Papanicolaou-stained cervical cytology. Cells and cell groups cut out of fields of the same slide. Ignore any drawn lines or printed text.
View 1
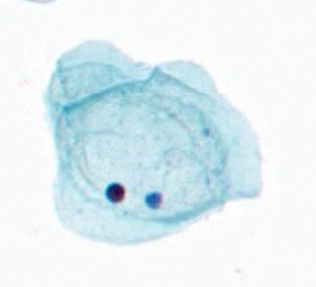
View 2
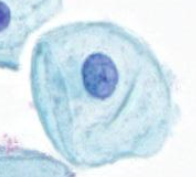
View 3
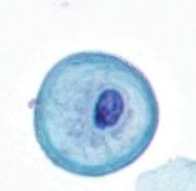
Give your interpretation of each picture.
View 1: superficial squamous cell(s)
View 2: parabasal cell(s)
View 3: parabasal cell(s)